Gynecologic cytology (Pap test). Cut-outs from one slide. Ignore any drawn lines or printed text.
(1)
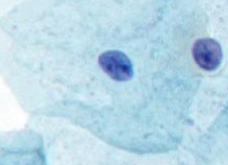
{"finding": "intermediate squamous cell(s)", "category": "normal cellular component"}
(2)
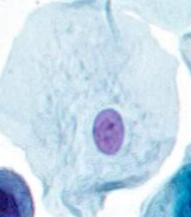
{"finding": "intermediate squamous cell(s)", "category": "normal cellular component"}
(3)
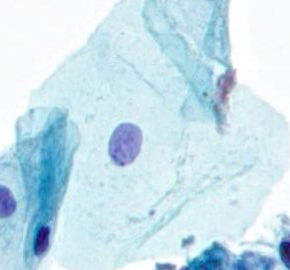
{"finding": "intermediate squamous cell(s)", "category": "normal cellular component"}
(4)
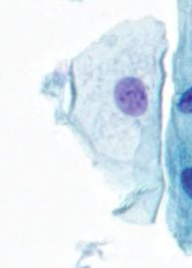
{"finding": "intermediate squamous cell(s)", "category": "normal cellular component"}
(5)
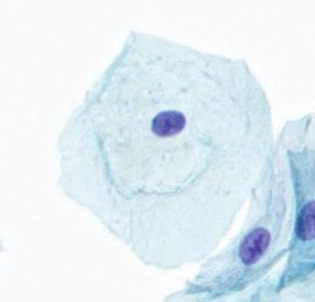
{"finding": "intermediate squamous cell(s)", "category": "normal cellular component"}
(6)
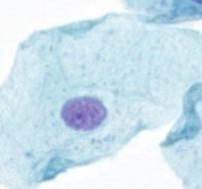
{"finding": "intermediate squamous cell(s)", "category": "normal cellular component"}